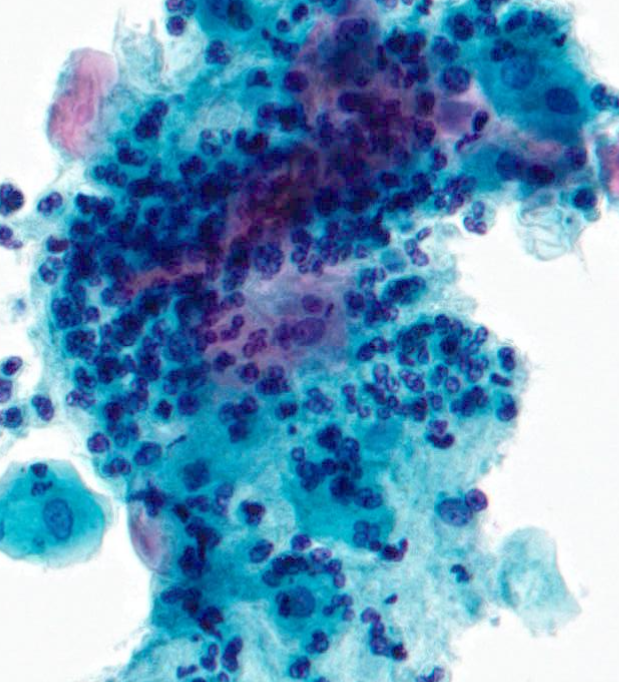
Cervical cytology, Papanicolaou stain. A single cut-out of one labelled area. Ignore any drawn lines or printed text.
Polymorphonuclear neutrophil(s).